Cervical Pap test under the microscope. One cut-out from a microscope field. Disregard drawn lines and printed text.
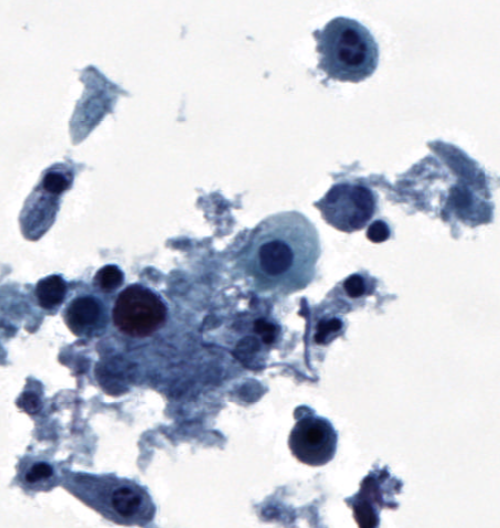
Parabasal cell(s).